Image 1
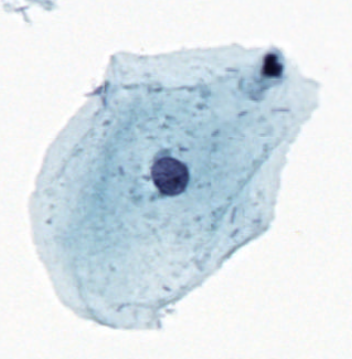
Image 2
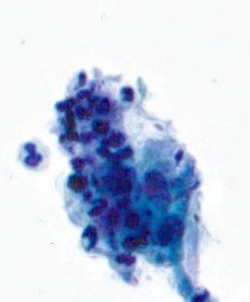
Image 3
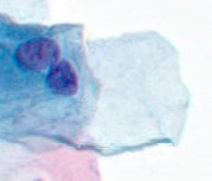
Cervical cytology, Papanicolaou stain.
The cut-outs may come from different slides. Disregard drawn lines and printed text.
Image 1: intermediate squamous cell(s)
Image 2: neutrophil(s)
Image 3: intermediate squamous cell(s)